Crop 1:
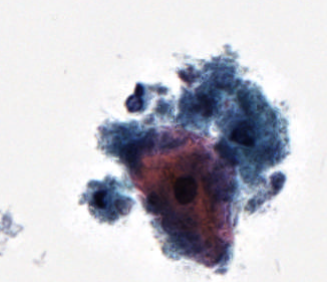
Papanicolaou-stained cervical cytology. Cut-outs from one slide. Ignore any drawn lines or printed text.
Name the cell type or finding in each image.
Gardnerella vaginalis.
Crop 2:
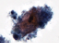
Read as Gardnerella vaginalis.
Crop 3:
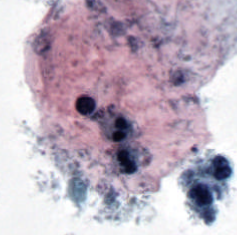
The finding here is superficial squamous cell(s).
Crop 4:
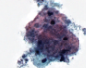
Superficial squamous cell(s).
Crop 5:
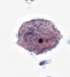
Gardnerella vaginalis. Category: organism.